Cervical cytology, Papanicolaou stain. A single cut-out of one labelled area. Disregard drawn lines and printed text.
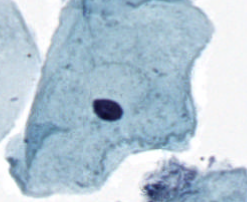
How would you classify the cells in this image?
Interpretation: superficial squamous cell(s).